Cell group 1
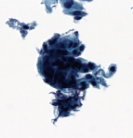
Gynecologic cytology (Pap test).
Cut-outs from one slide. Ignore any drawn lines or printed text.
Finding: parabasal cell(s)
Category: normal cellular component
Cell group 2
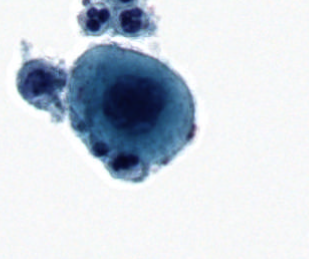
Finding: parabasal cell(s)
Category: normal cellular component
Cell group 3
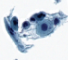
Finding: parabasal cell(s)
Category: normal cellular component
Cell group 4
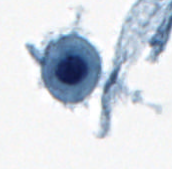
Finding: parabasal cell(s)
Category: normal cellular component
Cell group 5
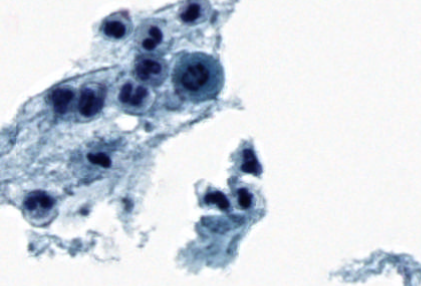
Finding: parabasal cell(s)
Category: normal cellular component